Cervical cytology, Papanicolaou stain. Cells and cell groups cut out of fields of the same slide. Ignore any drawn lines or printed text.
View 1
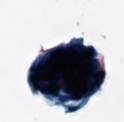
{"finding": "ASC-H", "category": "epithelial cell abnormality, squamous"}
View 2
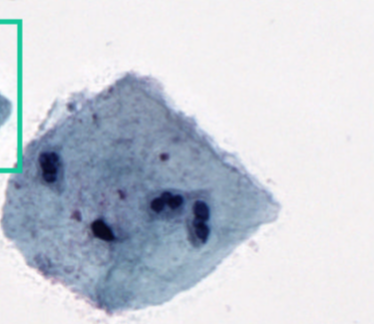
{"finding": "superficial squamous cell(s)", "category": "normal cellular component"}
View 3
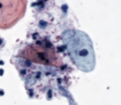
{"finding": "Gardnerella vaginalis", "category": "organism"}